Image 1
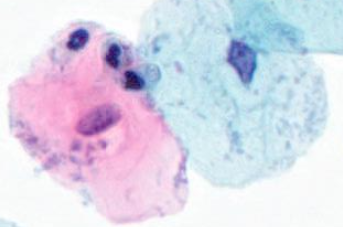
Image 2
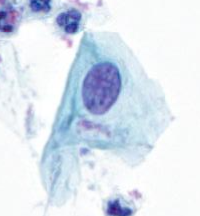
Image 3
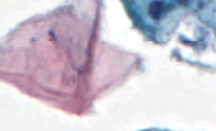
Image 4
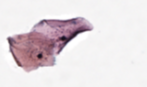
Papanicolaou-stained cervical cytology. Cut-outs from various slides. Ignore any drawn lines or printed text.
Image 1: Gardnerella vaginalis
Image 2: atypical squamous cells of undetermined significance (ASC-US)
Image 3: superficial squamous cell(s)
Image 4: superficial squamous cell(s)